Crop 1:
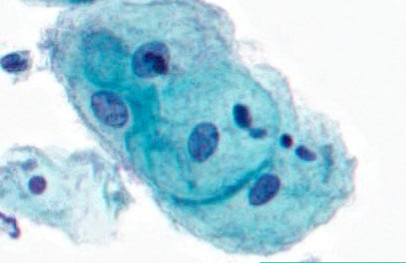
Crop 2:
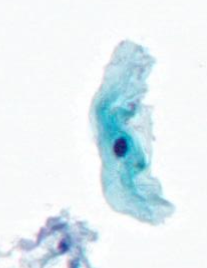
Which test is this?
Cervical cytology, Papanicolaou stain.
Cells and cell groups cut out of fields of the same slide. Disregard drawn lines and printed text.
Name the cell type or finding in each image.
Crop 1: intermediate squamous cell(s)
Crop 2: superficial squamous cell(s)